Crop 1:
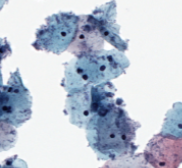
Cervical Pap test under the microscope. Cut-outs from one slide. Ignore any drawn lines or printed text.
{"finding": "Gardnerella vaginalis", "category": "organism"}
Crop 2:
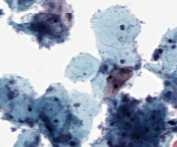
{"finding": "Gardnerella vaginalis", "category": "organism"}
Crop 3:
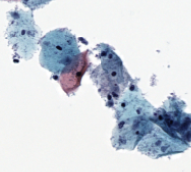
{"finding": "Gardnerella vaginalis", "category": "organism"}